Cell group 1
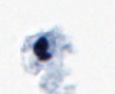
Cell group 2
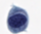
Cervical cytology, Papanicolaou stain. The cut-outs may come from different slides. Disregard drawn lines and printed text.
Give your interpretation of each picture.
Cell group 1: polymorphonuclear neutrophil(s)
Cell group 2: ASC-H